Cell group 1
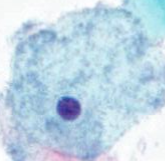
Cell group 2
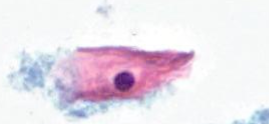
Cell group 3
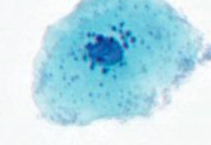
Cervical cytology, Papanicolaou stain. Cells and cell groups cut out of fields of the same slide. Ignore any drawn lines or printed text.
Cell group 1: Gardnerella vaginalis (shift in flora suggestive of bacterial vaginosis)
Cell group 2: keratotic change
Cell group 3: intermediate squamous cell(s)